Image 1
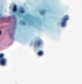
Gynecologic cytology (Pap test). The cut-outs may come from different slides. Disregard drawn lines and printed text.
Interpretation: Trichomonas vaginalis.
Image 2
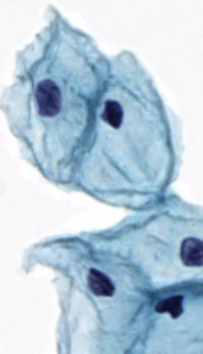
This shows intermediate squamous cell(s).